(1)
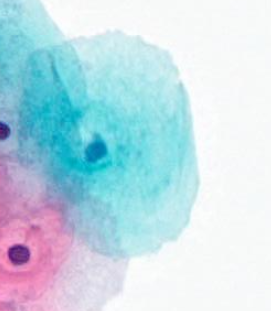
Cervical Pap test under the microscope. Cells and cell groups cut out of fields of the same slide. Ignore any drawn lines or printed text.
Read as superficial squamous cell(s).
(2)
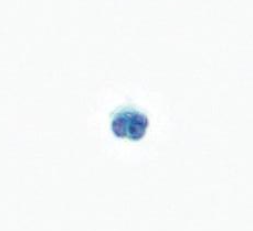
Neutrophil(s).
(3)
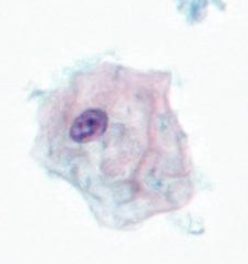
Intermediate squamous cell(s).